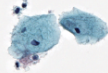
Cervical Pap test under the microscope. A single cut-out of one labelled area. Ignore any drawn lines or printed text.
Superficial squamous cell(s).